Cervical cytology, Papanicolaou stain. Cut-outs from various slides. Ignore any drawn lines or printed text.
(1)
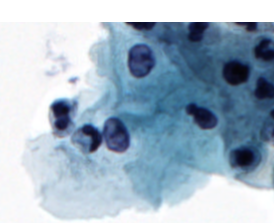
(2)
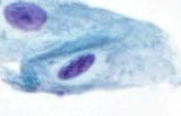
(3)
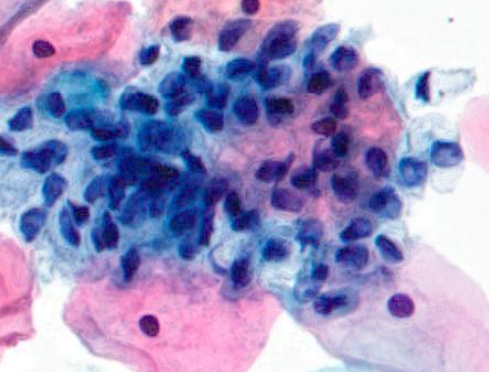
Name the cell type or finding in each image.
Image 1: intermediate squamous cell(s)
Image 2: superficial squamous cell(s)
Image 3: endocervical glandular cell(s)